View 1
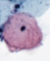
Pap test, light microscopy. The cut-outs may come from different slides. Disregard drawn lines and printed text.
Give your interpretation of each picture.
Superficial squamous cell(s).
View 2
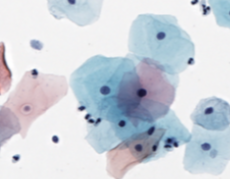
Read as intermediate squamous cell(s).
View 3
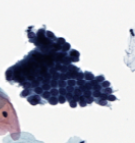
Endocervical cell(s). Category: normal cellular component.
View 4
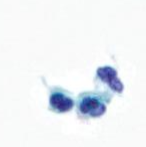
Interpretation: neutrophil(s).
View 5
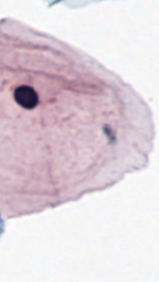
This shows superficial squamous cell(s).
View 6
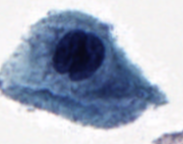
ASC-H. Category: epithelial cell abnormality, squamous.
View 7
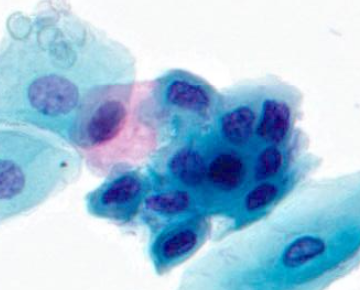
Interpretation: cellular changes consistent with herpes simplex virus.
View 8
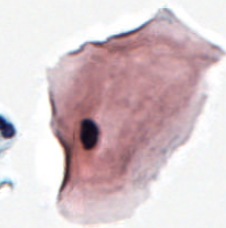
Read as superficial squamous cell(s).